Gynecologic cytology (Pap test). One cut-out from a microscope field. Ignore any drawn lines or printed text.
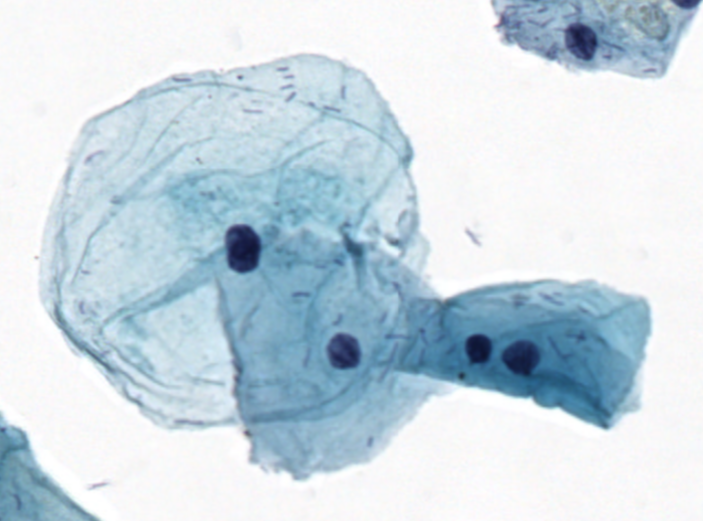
Finding: superficial squamous cell(s)
Category: normal cellular component